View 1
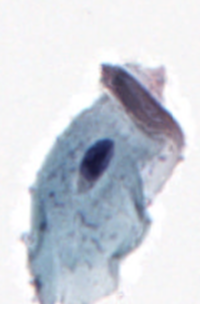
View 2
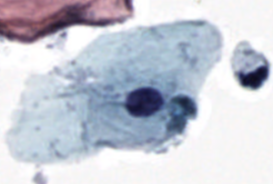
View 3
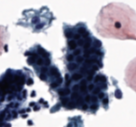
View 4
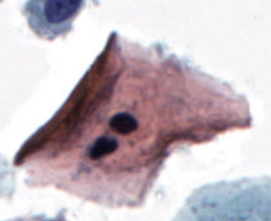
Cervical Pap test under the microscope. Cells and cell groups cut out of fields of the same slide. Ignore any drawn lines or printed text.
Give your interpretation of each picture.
View 1: superficial squamous cell(s)
View 2: superficial squamous cell(s)
View 3: endocervical cell(s)
View 4: superficial squamous cell(s)